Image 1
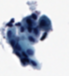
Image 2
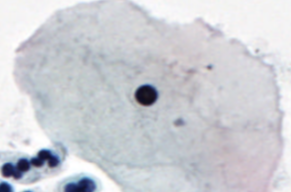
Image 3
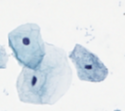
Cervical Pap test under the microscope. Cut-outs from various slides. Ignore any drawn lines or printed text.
Image 1: squamous metaplasia
Image 2: superficial squamous cell(s)
Image 3: superficial squamous cell(s)